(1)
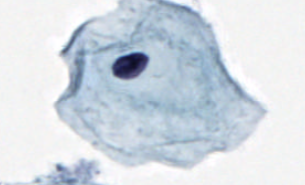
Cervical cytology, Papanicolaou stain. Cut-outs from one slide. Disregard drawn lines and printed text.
Read as intermediate squamous cell(s).
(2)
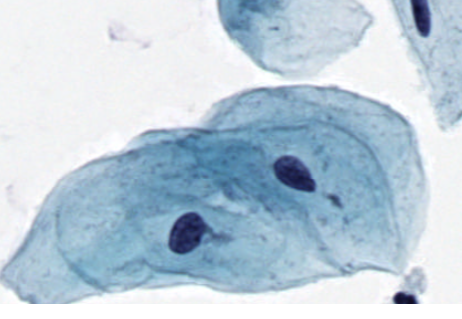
Seen here: intermediate squamous cell(s) (category: normal cellular component).
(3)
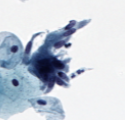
Interpretation: endocervical glandular cell(s).